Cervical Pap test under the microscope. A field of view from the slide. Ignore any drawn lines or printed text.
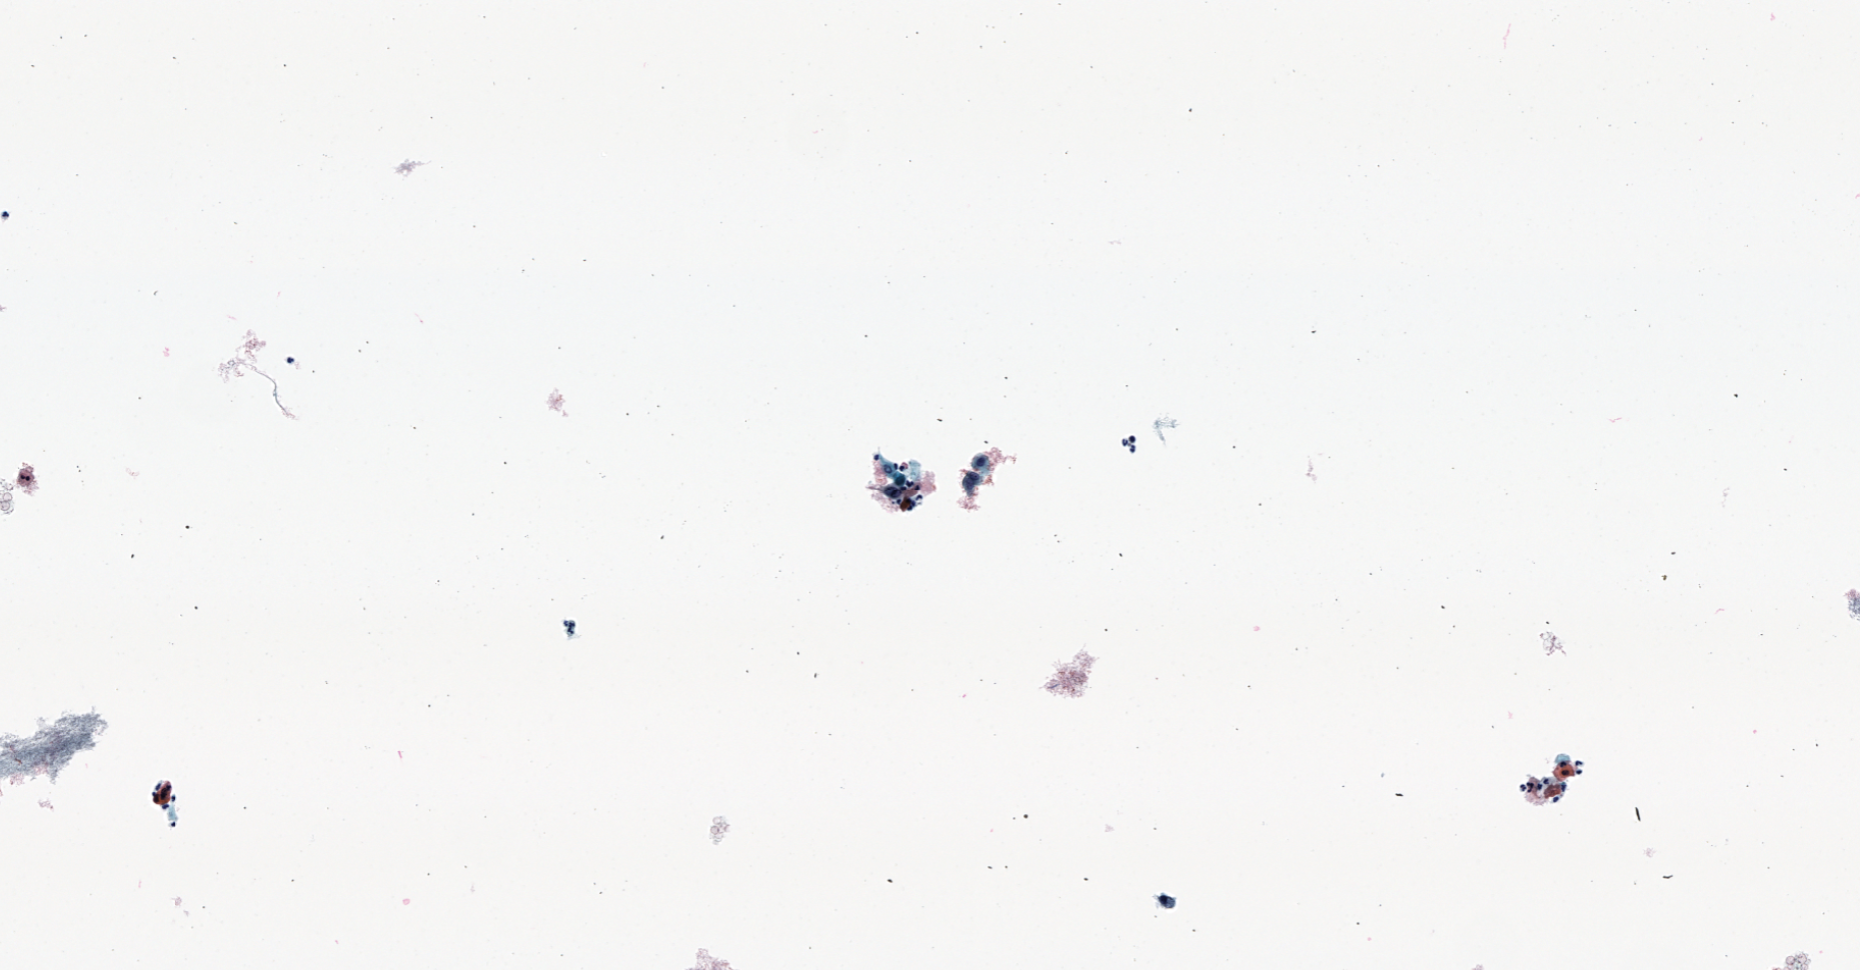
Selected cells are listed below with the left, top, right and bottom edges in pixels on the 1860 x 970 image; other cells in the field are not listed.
- left=1102, top=419, right=1159, bottom=477: polymorphonuclear neutrophil(s)